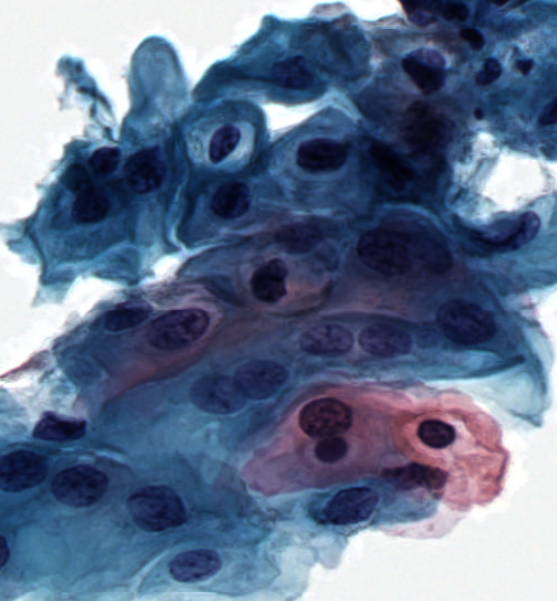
Gynecologic cytology (Pap test).
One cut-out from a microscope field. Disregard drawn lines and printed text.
Read as LSIL.